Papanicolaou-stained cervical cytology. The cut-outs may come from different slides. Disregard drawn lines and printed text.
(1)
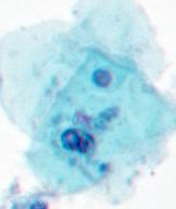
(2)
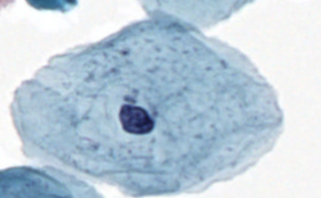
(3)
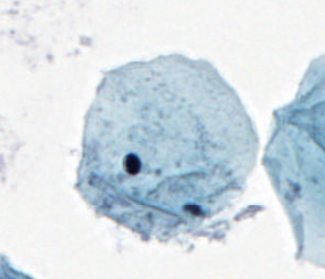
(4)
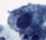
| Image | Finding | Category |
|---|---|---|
| 1 | superficial squamous cell(s) | normal cellular component |
| 2 | intermediate squamous cell(s) | normal cellular component |
| 3 | Gardnerella vaginalis | organism |
| 4 | LSIL | epithelial cell abnormality, squamous |